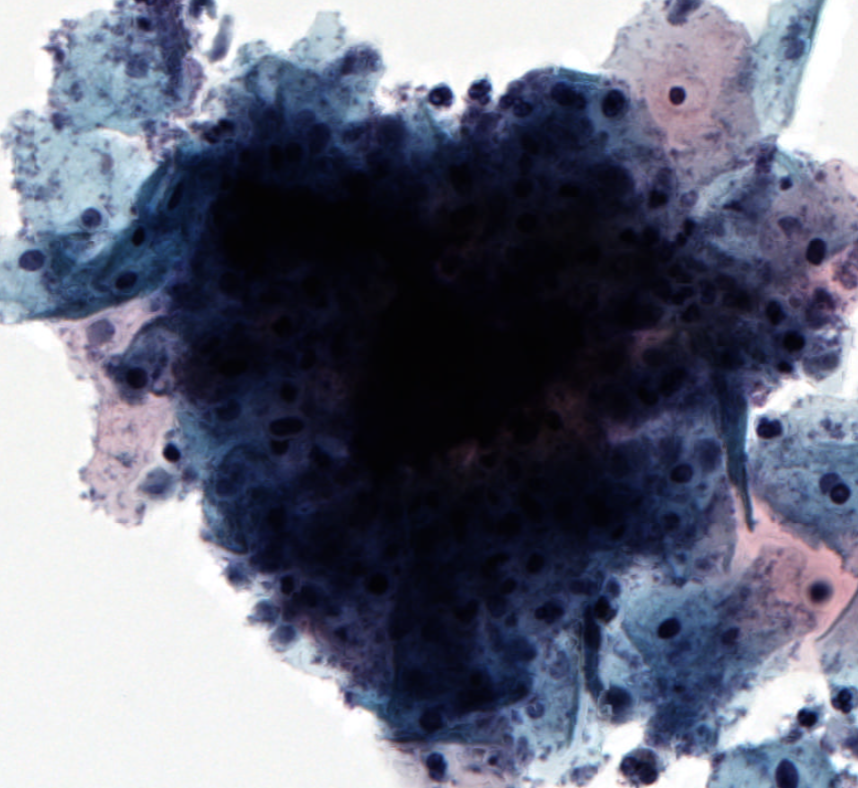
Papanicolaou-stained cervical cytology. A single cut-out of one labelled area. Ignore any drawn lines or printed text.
Gardnerella vaginalis (shift in flora suggestive of bacterial vaginosis).